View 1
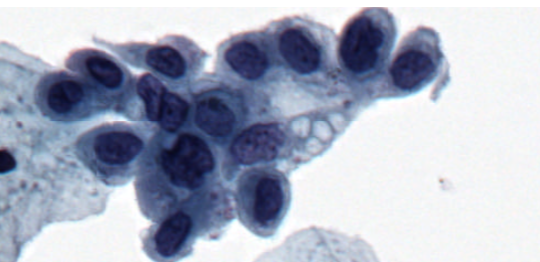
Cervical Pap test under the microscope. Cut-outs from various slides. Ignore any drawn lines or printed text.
Finding: HSIL
Category: epithelial cell abnormality, squamous
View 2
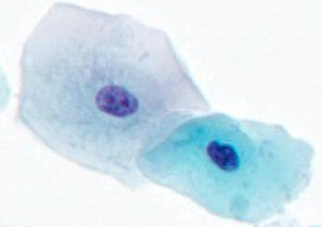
Finding: intermediate squamous cell(s)
Category: normal cellular component
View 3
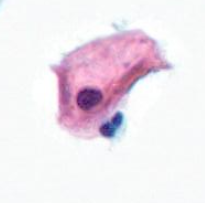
Finding: atypical squamous cells of undetermined significance (ASC-US)
Category: epithelial cell abnormality, squamous